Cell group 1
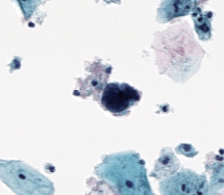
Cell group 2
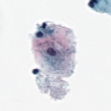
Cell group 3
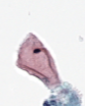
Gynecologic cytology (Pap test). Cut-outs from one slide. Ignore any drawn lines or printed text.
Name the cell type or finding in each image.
Cell group 1: cell(s) infected with herpes simplex virus (HSV)
Cell group 2: intermediate squamous cell(s)
Cell group 3: superficial squamous cell(s)